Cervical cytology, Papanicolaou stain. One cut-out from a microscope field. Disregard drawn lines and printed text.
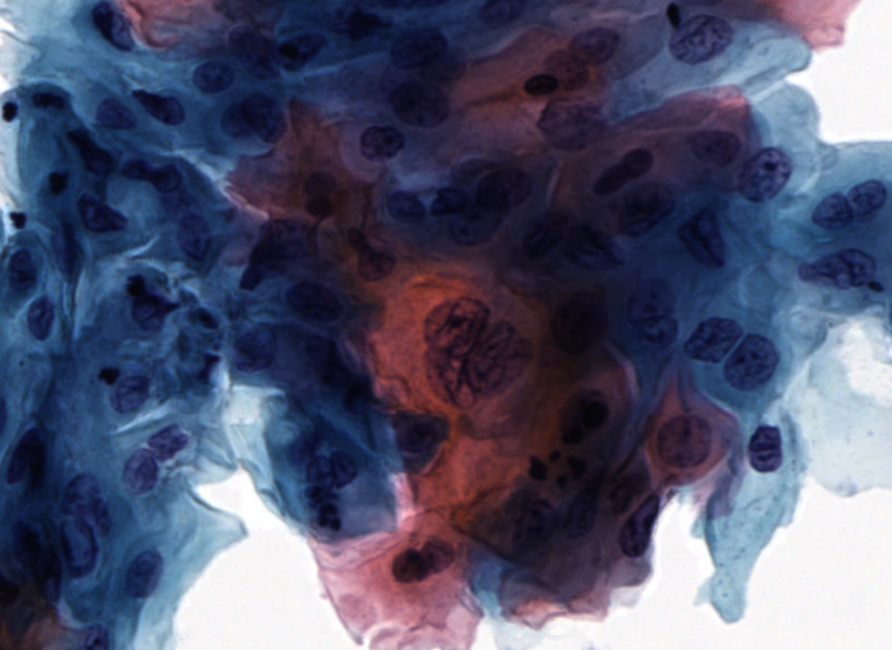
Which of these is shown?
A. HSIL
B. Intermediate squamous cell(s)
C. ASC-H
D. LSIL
D. LSIL